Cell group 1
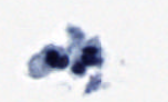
Cervical Pap test under the microscope.
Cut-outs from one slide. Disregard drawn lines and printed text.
Finding: neutrophil(s)
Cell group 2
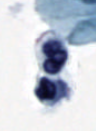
Finding: neutrophil(s)
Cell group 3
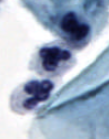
Finding: neutrophil(s)